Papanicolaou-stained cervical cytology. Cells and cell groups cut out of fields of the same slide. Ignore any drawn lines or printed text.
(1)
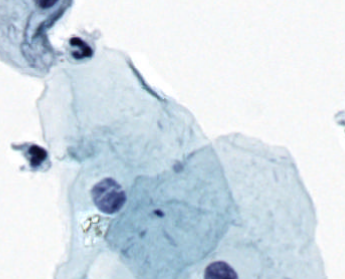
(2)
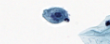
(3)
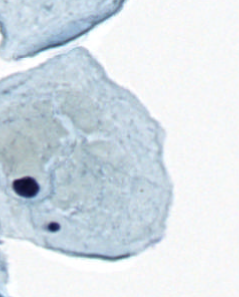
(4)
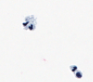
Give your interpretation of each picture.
Image 1: intermediate squamous cell(s)
Image 2: squamous metaplasia
Image 3: superficial squamous cell(s)
Image 4: neutrophil(s)